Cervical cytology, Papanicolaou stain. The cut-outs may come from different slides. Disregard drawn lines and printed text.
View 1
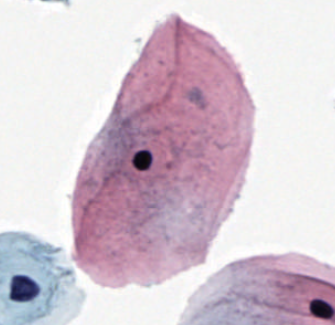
Superficial squamous cell(s).
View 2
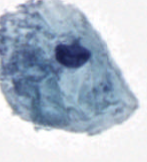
Intermediate squamous cell(s).
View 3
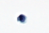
Read as neutrophil(s).
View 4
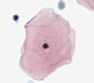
Interpretation: superficial squamous cell(s).